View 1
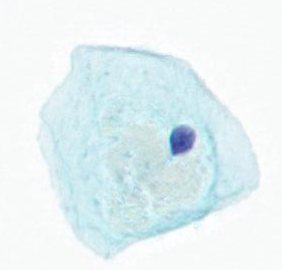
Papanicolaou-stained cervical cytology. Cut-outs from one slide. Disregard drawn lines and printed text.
Intermediate squamous cell(s). Category: normal cellular component.
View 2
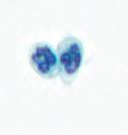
Interpretation: polymorphonuclear neutrophil(s).